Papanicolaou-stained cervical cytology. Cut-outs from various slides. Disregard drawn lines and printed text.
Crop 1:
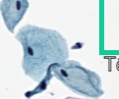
The finding here is intermediate squamous cell(s).
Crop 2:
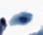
The finding here is squamous metaplasia.
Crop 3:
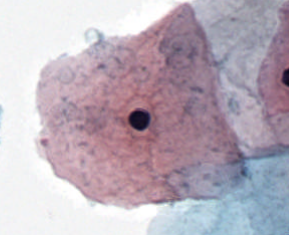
This shows superficial squamous cell(s).
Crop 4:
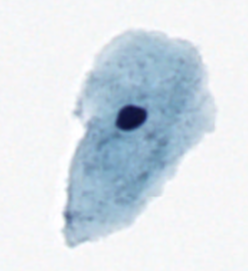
The finding here is intermediate squamous cell(s).
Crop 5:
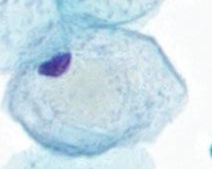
This shows superficial squamous cell(s).
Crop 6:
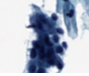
Parabasal cell(s). Category: normal cellular component.
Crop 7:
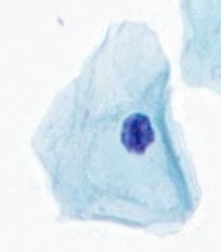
Read as intermediate squamous cell(s).
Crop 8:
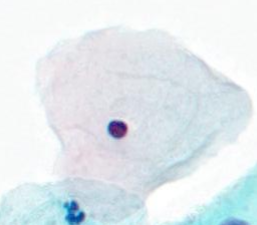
Interpretation: superficial squamous cell(s).